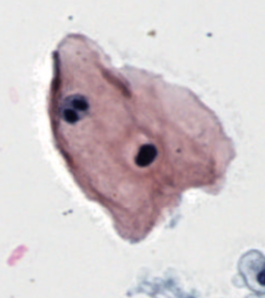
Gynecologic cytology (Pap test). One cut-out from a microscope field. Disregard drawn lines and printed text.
Read as superficial squamous cell(s).